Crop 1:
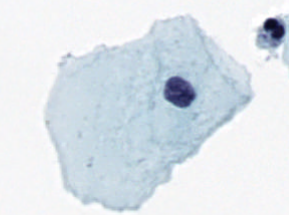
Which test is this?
Cervical cytology, Papanicolaou stain.
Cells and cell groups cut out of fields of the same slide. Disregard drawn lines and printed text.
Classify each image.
Superficial squamous cell(s).
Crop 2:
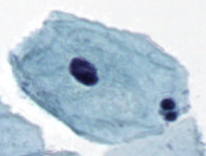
Seen here: superficial squamous cell(s) (category: normal cellular component).
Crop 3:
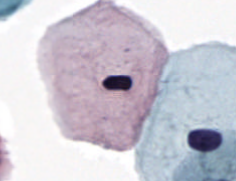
Read as superficial squamous cell(s).
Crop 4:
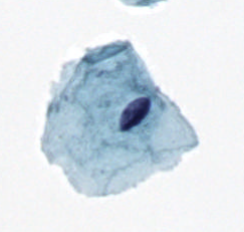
This shows intermediate squamous cell(s).
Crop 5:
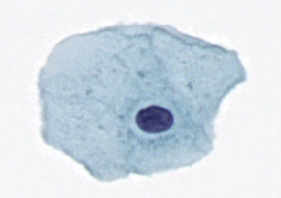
The finding here is intermediate squamous cell(s).